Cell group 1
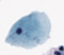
Pap test, light microscopy.
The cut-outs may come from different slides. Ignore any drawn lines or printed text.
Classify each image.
Interpretation: superficial squamous cell(s).
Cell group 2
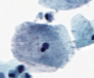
Seen here: Gardnerella vaginalis (shift in flora suggestive of bacterial vaginosis) (category: organism).
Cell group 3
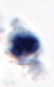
Polymorphonuclear neutrophil(s).
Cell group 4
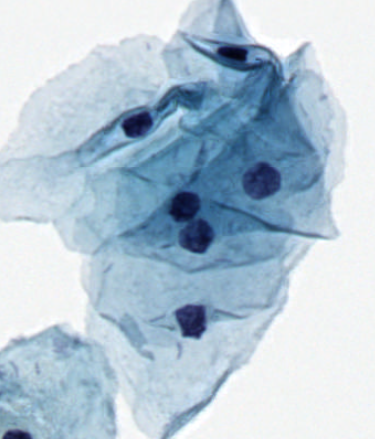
The finding here is intermediate squamous cell(s).
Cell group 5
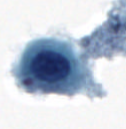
Parabasal cell(s).